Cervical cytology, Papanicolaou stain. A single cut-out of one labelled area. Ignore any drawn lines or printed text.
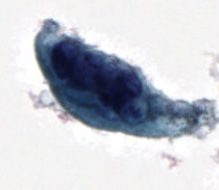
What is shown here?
Atypical glandular cells, NOS.